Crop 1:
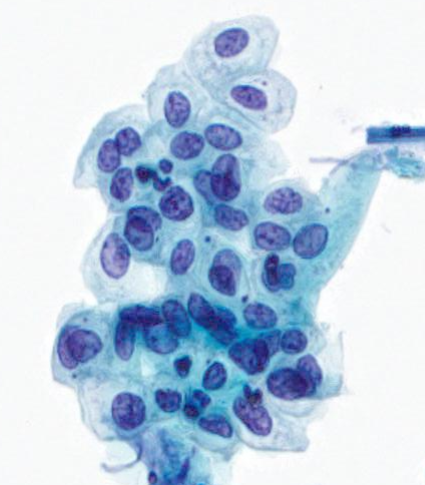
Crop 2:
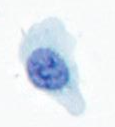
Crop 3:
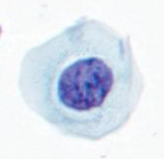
Cervical cytology, Papanicolaou stain.
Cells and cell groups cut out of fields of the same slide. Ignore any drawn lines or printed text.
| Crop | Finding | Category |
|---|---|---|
| 1 | atypical squamous cells, cannot exclude HSIL (ASC-H) | epithelial cell abnormality, squamous |
| 2 | HSIL | epithelial cell abnormality, squamous |
| 3 | HSIL | epithelial cell abnormality, squamous |